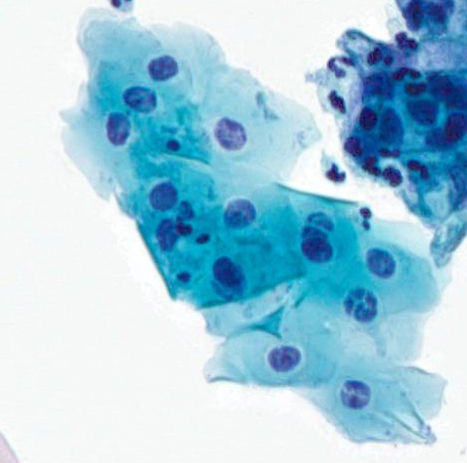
Papanicolaou-stained cervical cytology.
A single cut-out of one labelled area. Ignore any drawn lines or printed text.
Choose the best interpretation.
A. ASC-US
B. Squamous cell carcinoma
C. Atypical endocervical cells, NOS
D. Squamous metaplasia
D. Squamous metaplasia